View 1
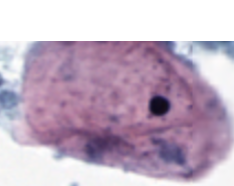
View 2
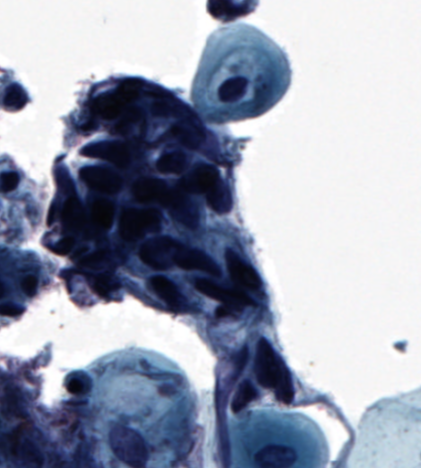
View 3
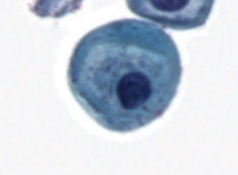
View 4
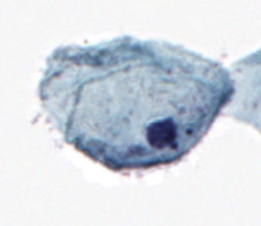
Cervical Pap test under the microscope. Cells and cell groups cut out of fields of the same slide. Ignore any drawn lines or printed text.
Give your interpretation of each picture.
View 1: superficial squamous cell(s)
View 2: endocervical glandular cell(s)
View 3: squamous metaplasia
View 4: intermediate squamous cell(s)